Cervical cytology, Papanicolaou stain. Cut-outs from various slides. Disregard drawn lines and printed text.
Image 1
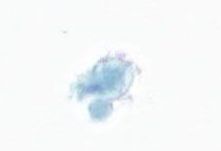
The finding here is Trichomonas vaginalis.
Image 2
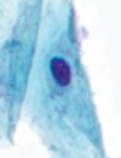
Interpretation: superficial squamous cell(s).
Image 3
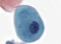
This shows squamous metaplasia.
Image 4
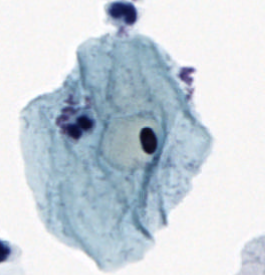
Interpretation: superficial squamous cell(s).
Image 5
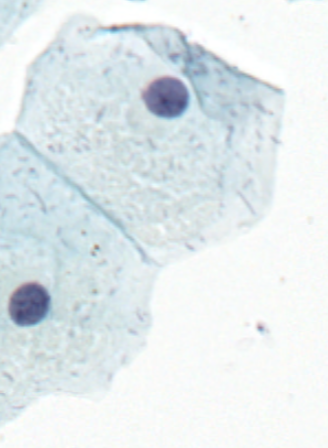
This shows intermediate squamous cell(s).